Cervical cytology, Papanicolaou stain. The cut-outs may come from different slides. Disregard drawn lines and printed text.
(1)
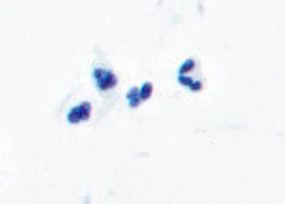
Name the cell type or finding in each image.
Interpretation: neutrophil(s).
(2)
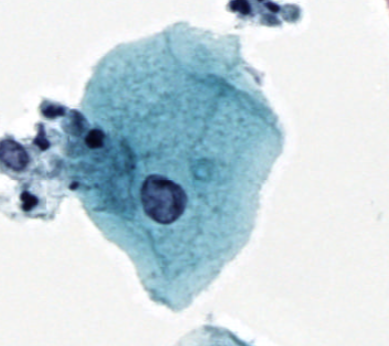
The finding here is squamous cell(s) with repair.
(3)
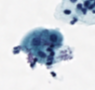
Basal cell(s). Category: normal cellular component.
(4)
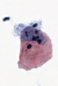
Superficial squamous cell(s).